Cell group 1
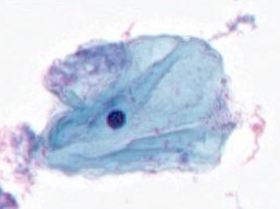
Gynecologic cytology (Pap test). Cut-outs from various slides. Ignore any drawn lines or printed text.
Read as superficial squamous cell(s).
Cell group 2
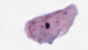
Superficial squamous cell(s).
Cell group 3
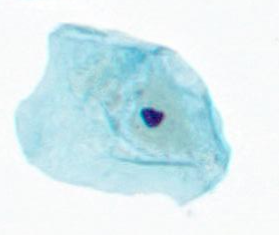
Read as superficial squamous cell(s).